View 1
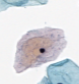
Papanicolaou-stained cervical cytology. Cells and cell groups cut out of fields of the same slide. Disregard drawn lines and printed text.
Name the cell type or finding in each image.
Interpretation: superficial squamous cell(s).
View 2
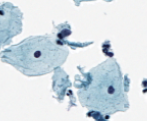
Seen here: intermediate squamous cell(s) (category: normal cellular component).
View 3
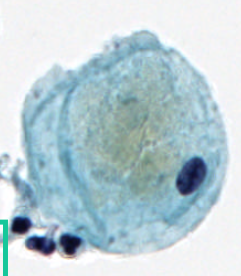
Interpretation: intermediate squamous cell(s).
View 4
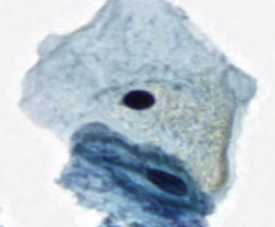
Interpretation: intermediate squamous cell(s).
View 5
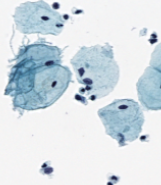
Read as intermediate squamous cell(s).